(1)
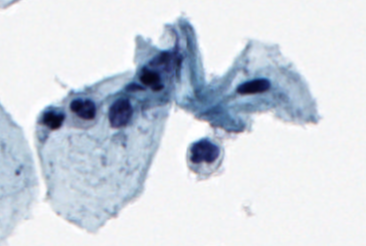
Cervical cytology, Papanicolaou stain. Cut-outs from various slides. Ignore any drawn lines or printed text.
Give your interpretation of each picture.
This shows superficial squamous cell(s).
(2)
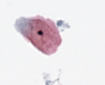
Superficial squamous cell(s). Category: normal cellular component.
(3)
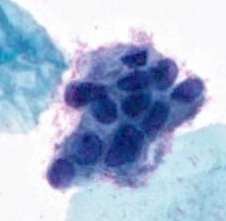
The finding here is high-grade squamous intraepithelial lesion (HSIL).
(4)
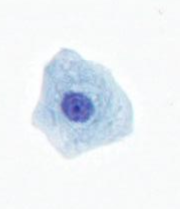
Parabasal cell(s). Category: normal cellular component.
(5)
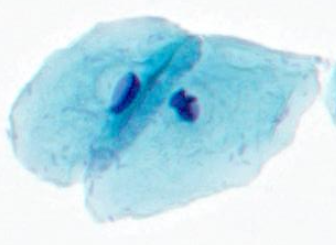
Seen here: superficial squamous cell(s) (category: normal cellular component).